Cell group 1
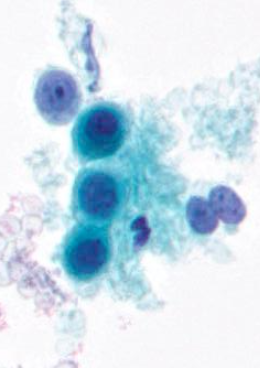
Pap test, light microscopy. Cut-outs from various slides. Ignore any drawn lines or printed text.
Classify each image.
This shows adenocarcinoma, NOS.
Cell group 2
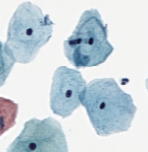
This shows intermediate squamous cell(s).
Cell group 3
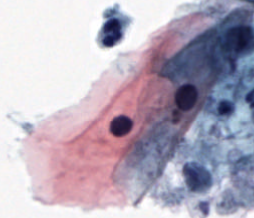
The finding here is superficial squamous cell(s).
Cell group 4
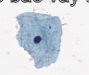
Intermediate squamous cell(s).
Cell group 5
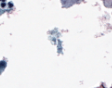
Read as Trichomonas vaginalis.
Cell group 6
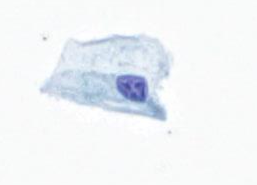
Intermediate squamous cell(s).